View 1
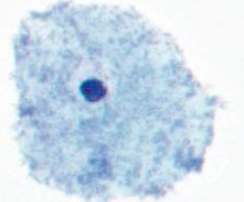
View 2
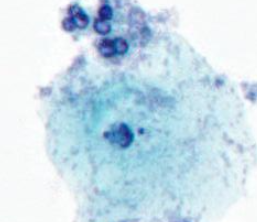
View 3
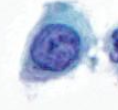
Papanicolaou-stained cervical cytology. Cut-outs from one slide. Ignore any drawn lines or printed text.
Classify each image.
View 1: Gardnerella vaginalis
View 2: Gardnerella vaginalis
View 3: ASC-H